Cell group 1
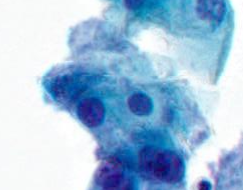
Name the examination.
Papanicolaou-stained cervical cytology.
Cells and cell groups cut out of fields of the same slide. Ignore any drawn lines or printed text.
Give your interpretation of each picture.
Gardnerella vaginalis. Category: organism.
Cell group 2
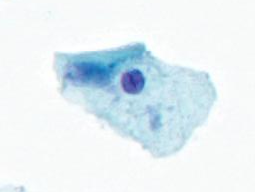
The finding here is intermediate squamous cell(s).
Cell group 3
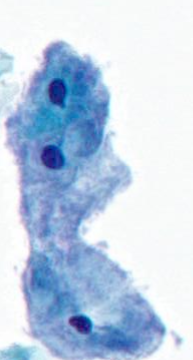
Gardnerella vaginalis.
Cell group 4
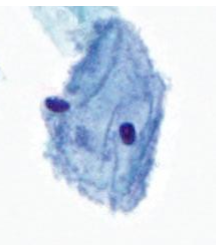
Gardnerella vaginalis. Category: organism.
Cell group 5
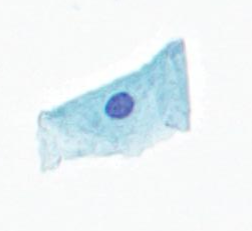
Intermediate squamous cell(s). Category: normal cellular component.
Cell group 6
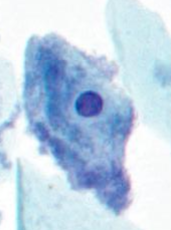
Read as Gardnerella vaginalis.